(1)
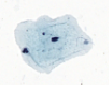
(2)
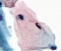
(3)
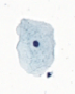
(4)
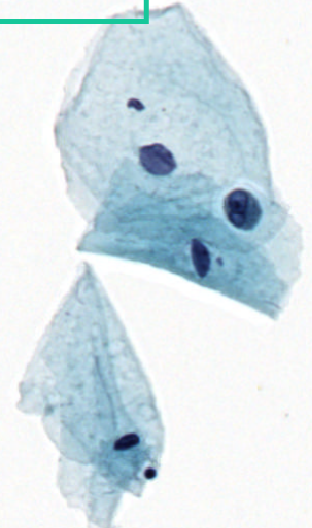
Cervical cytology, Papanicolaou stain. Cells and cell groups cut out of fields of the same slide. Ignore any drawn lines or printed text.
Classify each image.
Image 1: superficial squamous cell(s)
Image 2: superficial squamous cell(s)
Image 3: superficial squamous cell(s)
Image 4: intermediate squamous cell(s)